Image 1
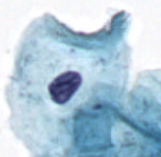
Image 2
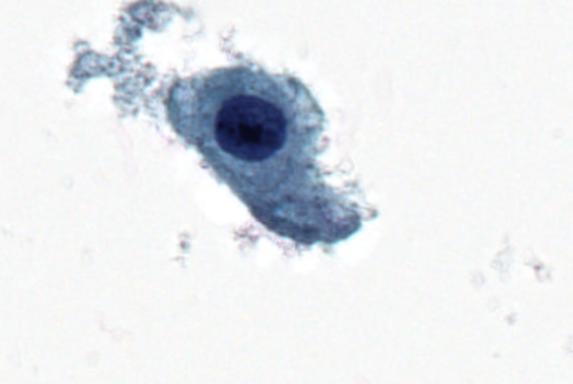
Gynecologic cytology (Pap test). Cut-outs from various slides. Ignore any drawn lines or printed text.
Image 1: intermediate squamous cell(s)
Image 2: atypical squamous cells of undetermined significance (ASC-US)